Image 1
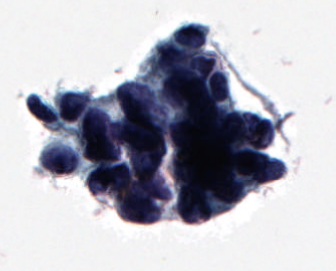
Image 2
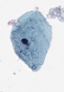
Cervical cytology, Papanicolaou stain.
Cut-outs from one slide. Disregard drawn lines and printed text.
{"image_1": "atypical glandular cells, NOS", "image_2": "intermediate squamous cell(s)"}